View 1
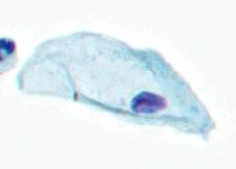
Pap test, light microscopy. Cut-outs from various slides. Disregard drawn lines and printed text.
{"finding": "intermediate squamous cell(s)", "category": "normal cellular component"}
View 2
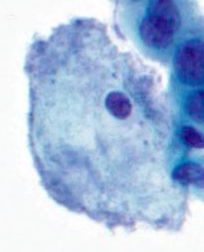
{"finding": "Gardnerella vaginalis", "category": "organism"}
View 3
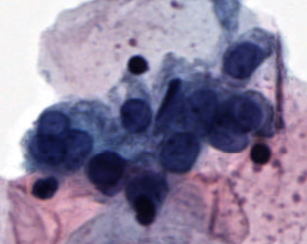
{"finding": "endocervical cell(s)", "category": "normal cellular component"}